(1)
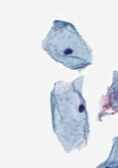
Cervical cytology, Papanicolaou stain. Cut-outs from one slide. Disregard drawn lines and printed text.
This shows intermediate squamous cell(s).
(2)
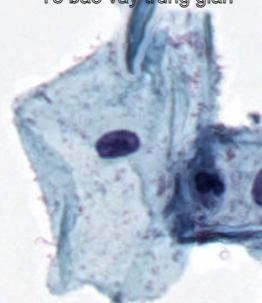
The finding here is intermediate squamous cell(s).
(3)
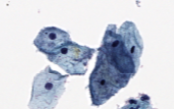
Interpretation: intermediate squamous cell(s).
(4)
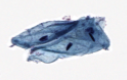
Intermediate squamous cell(s).
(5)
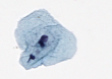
Read as intermediate squamous cell(s).